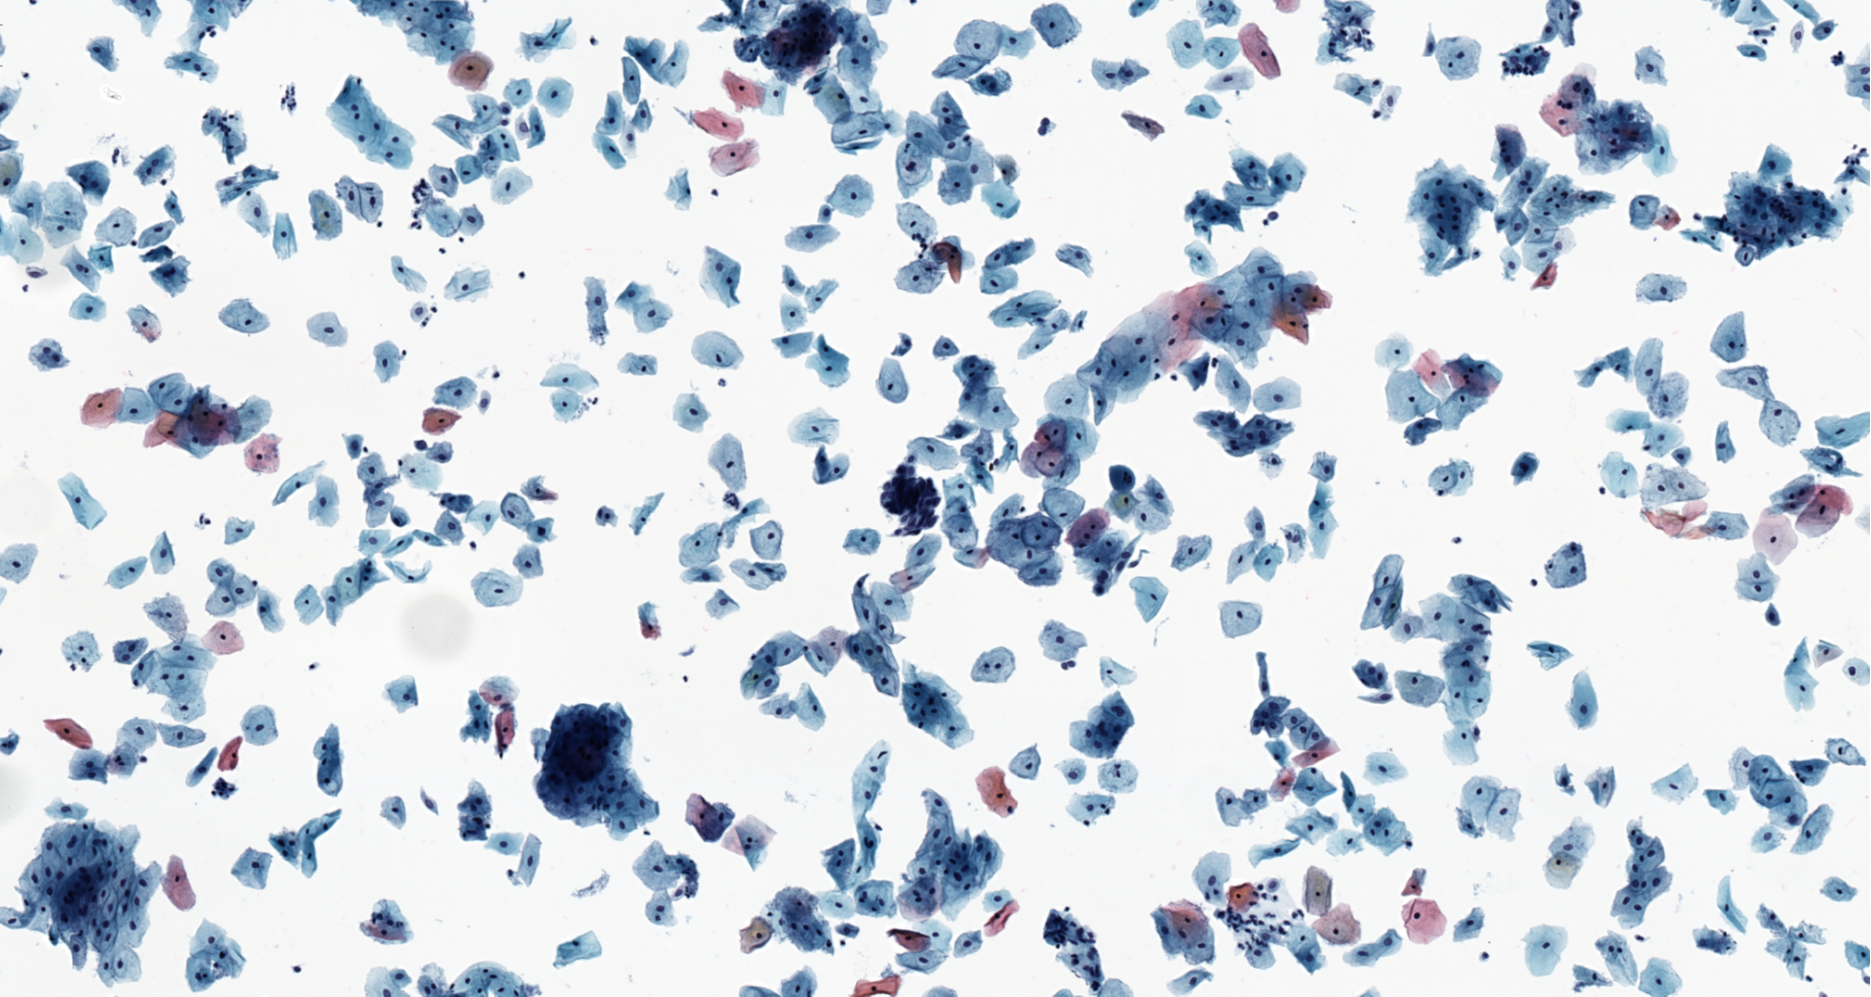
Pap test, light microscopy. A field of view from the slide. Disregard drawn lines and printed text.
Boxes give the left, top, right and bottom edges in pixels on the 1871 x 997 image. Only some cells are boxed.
- left=29, top=160, right=187, bottom=296: intermediate squamous cell(s)
- left=216, top=420, right=303, bottom=491: superficial squamous cell(s)
- left=309, top=73, right=431, bottom=183: intermediate squamous cell(s)
- left=629, top=253, right=866, bottom=399: intermediate squamous cell(s)
- left=686, top=59, right=787, bottom=206: superficial squamous cell(s)
- left=863, top=83, right=1026, bottom=248: intermediate squamous cell(s)
- left=1175, top=130, right=1333, bottom=251: intermediate squamous cell(s)
- left=1390, top=868, right=1465, bottom=968: superficial squamous cell(s)
- left=1586, top=328, right=1765, bottom=483: intermediate squamous cell(s)